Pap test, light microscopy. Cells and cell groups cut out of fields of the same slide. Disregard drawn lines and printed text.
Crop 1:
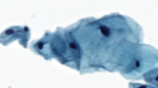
{"finding": "intermediate squamous cell(s)", "category": "normal cellular component"}
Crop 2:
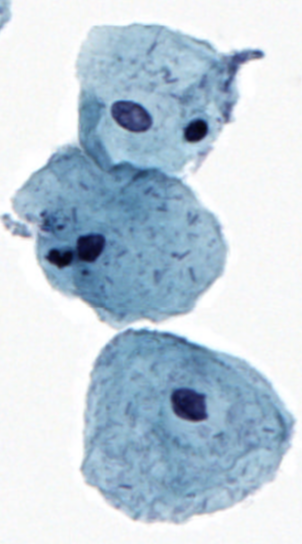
{"finding": "intermediate squamous cell(s)", "category": "normal cellular component"}